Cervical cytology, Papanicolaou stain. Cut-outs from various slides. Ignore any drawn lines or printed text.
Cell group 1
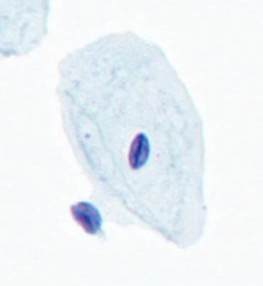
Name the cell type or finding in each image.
Intermediate squamous cell(s). Category: normal cellular component.
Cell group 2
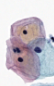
Superficial squamous cell(s).
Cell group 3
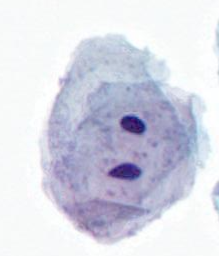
Read as superficial squamous cell(s).
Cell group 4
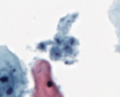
Read as Trichomonas vaginalis.